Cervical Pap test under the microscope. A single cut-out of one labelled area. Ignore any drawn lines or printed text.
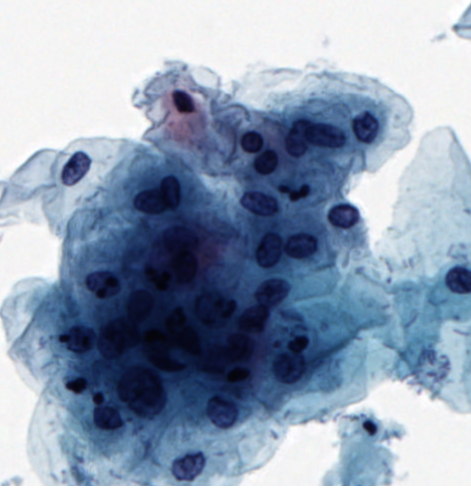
Finding: squamous cell(s) with repair
Category: non-neoplastic finding